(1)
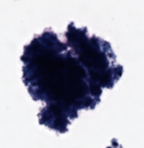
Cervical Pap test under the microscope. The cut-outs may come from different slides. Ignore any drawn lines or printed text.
This shows bacteria morphologically consistent with Actinomyces spp.
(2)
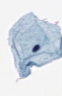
This shows intermediate squamous cell(s).
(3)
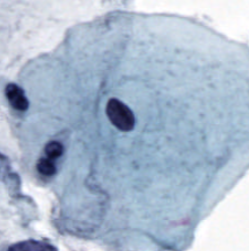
This shows intermediate squamous cell(s).
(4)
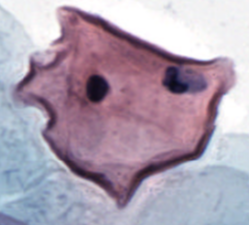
The finding here is superficial squamous cell(s).